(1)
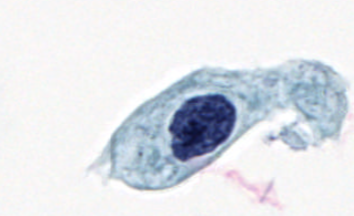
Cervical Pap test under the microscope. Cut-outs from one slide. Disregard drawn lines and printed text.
{"finding": "LSIL", "category": "epithelial cell abnormality, squamous"}
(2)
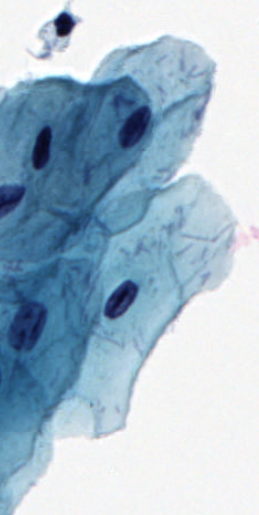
{"finding": "intermediate squamous cell(s)", "category": "normal cellular component"}
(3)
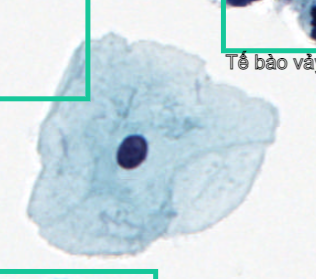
{"finding": "intermediate squamous cell(s)", "category": "normal cellular component"}
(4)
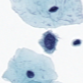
{"finding": "ASC-H", "category": "epithelial cell abnormality, squamous"}